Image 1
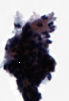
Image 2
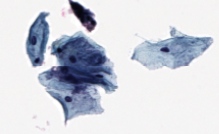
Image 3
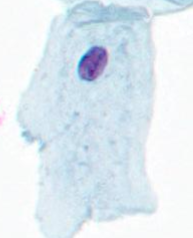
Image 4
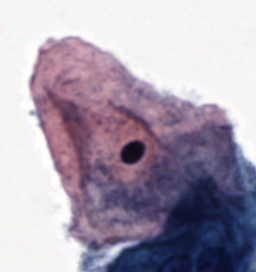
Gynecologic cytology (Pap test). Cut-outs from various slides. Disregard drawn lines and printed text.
Image 1: keratotic change
Image 2: intermediate squamous cell(s)
Image 3: intermediate squamous cell(s)
Image 4: superficial squamous cell(s)